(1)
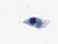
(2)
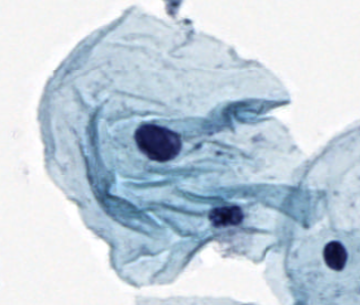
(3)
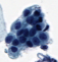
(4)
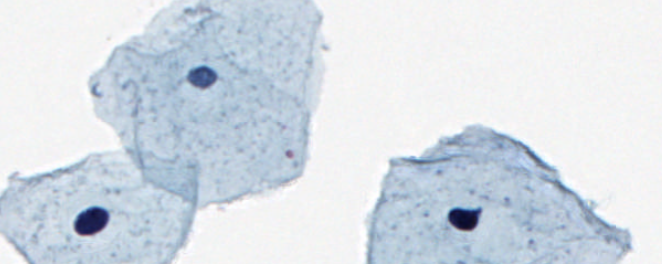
Cervical Pap test under the microscope.
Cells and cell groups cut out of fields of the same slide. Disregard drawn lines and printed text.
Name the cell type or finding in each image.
Image 1: polymorphonuclear neutrophil(s)
Image 2: intermediate squamous cell(s)
Image 3: squamous metaplasia
Image 4: superficial squamous cell(s)